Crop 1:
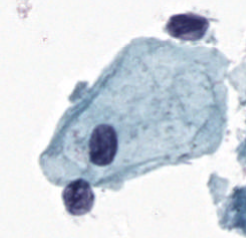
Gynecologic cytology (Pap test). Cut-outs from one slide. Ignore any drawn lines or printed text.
Intermediate squamous cell(s).
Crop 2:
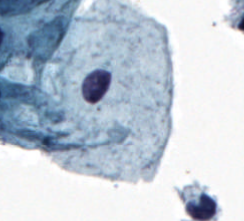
Interpretation: intermediate squamous cell(s).
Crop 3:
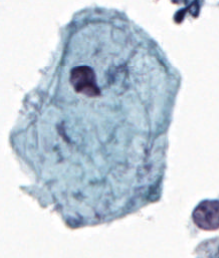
Intermediate squamous cell(s). Category: normal cellular component.
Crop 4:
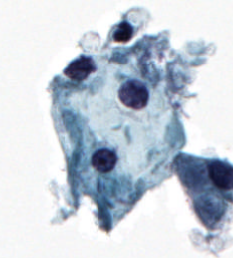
This shows intermediate squamous cell(s).
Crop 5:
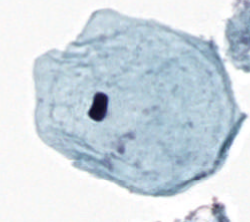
Seen here: superficial squamous cell(s) (category: normal cellular component).
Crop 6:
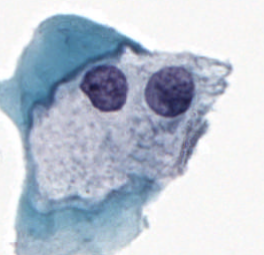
Interpretation: low-grade squamous intraepithelial lesion (LSIL).
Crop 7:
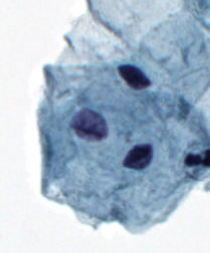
Interpretation: intermediate squamous cell(s).
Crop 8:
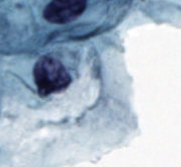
Read as low-grade squamous intraepithelial lesion (LSIL).